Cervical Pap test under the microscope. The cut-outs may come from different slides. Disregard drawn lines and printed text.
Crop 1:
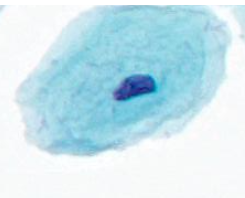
Interpretation: superficial squamous cell(s).
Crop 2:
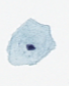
Intermediate squamous cell(s).
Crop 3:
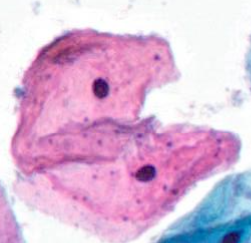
Superficial squamous cell(s).
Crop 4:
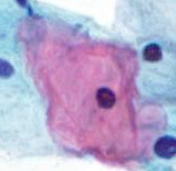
Interpretation: superficial squamous cell(s).
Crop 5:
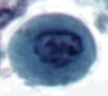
Seen here: parabasal cell(s) (category: normal cellular component).
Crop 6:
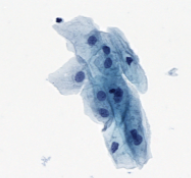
The finding here is intermediate squamous cell(s).